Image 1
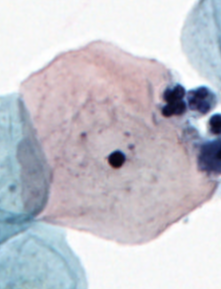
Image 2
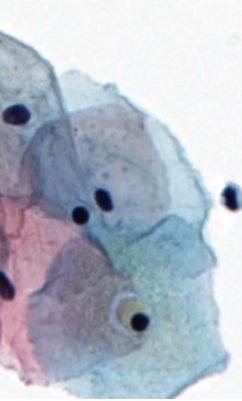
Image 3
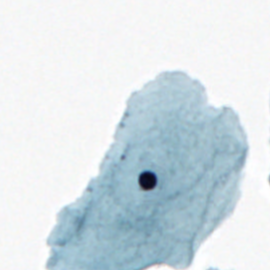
Pap test, light microscopy.
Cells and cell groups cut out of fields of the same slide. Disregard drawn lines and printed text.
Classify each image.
Image 1: superficial squamous cell(s)
Image 2: superficial squamous cell(s)
Image 3: superficial squamous cell(s)